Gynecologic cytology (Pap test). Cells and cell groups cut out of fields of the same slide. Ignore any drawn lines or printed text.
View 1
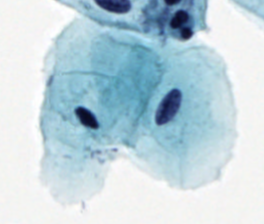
Superficial squamous cell(s).
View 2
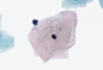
Interpretation: superficial squamous cell(s).